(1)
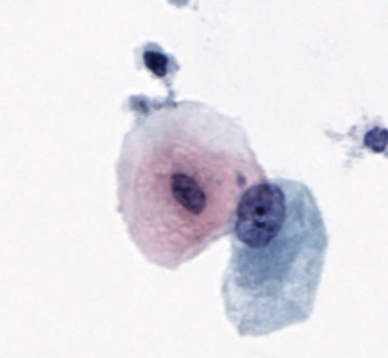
Cervical Pap test under the microscope.
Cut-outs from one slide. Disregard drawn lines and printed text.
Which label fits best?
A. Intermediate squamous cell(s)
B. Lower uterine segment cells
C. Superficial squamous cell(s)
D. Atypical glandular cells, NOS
A. Intermediate squamous cell(s)
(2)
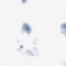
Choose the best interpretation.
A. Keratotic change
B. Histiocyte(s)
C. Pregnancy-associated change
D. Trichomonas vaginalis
D. Trichomonas vaginalis
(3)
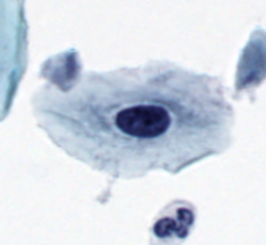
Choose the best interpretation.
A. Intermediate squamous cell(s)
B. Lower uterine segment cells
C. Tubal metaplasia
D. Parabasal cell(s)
A. Intermediate squamous cell(s)